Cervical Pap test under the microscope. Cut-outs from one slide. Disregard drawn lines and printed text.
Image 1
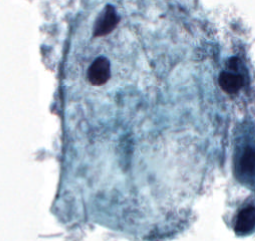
Finding: superficial squamous cell(s)
Category: normal cellular component
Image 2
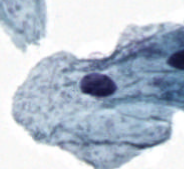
Finding: intermediate squamous cell(s)
Category: normal cellular component
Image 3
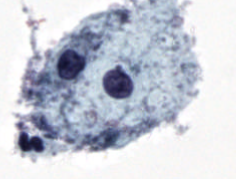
Finding: intermediate squamous cell(s)
Category: normal cellular component
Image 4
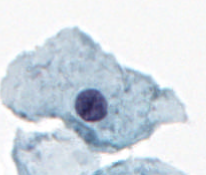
Finding: intermediate squamous cell(s)
Category: normal cellular component
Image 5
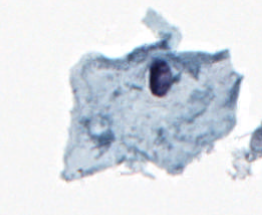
Finding: intermediate squamous cell(s)
Category: normal cellular component